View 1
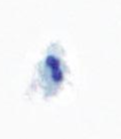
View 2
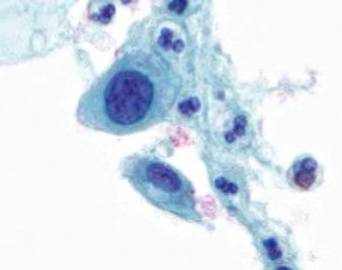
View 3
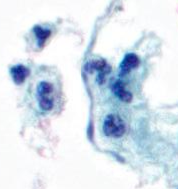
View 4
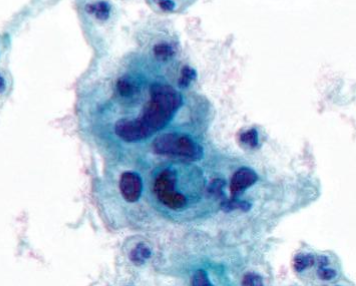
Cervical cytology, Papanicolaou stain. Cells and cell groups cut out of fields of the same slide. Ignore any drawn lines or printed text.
{"view_1": "neutrophil(s)", "view_2": "HSIL", "view_3": "neutrophil(s)", "view_4": "ASC-H"}